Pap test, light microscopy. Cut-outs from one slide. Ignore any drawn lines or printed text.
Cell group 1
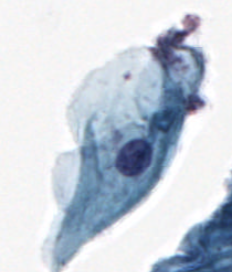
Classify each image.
Read as intermediate squamous cell(s).
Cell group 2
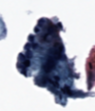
This shows endocervical glandular cell(s).
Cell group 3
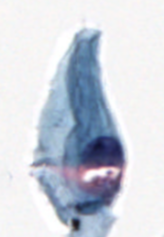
Intermediate squamous cell(s). Category: normal cellular component.
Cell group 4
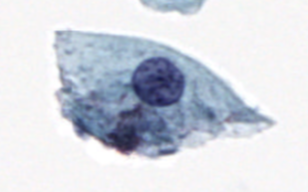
ASC-US.